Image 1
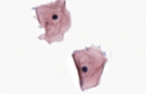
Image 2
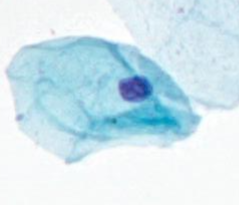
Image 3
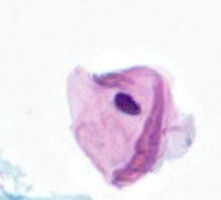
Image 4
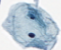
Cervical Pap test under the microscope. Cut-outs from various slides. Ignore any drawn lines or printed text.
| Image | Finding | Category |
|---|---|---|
| 1 | superficial squamous cell(s) | normal cellular component |
| 2 | intermediate squamous cell(s) | normal cellular component |
| 3 | superficial squamous cell(s) | normal cellular component |
| 4 | superficial squamous cell(s) | normal cellular component |